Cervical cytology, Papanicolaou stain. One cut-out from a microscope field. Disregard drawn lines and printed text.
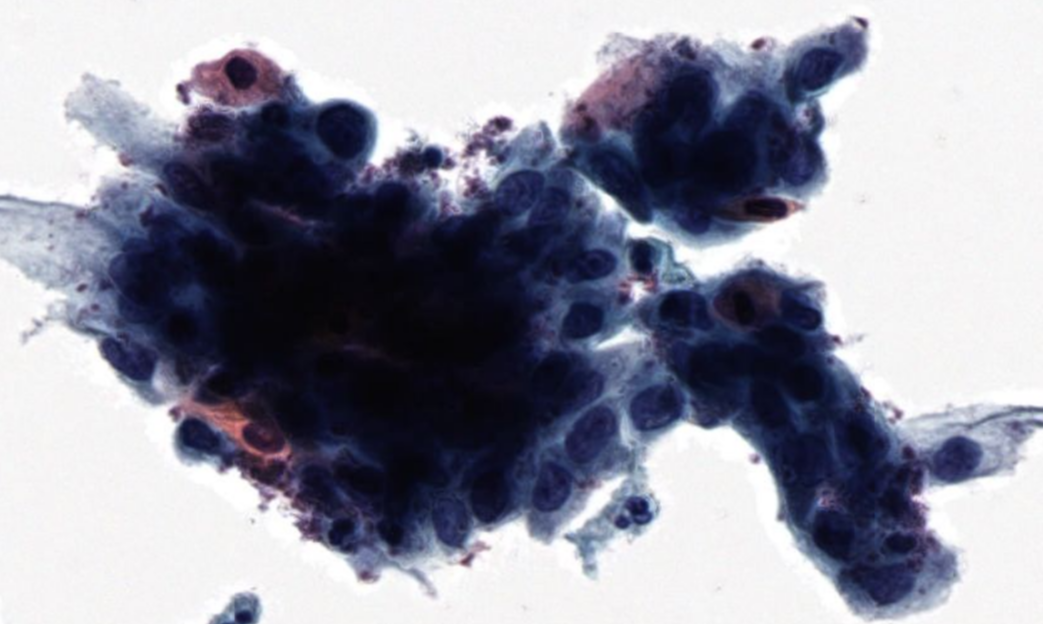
This shows high-grade squamous intraepithelial lesion (HSIL).